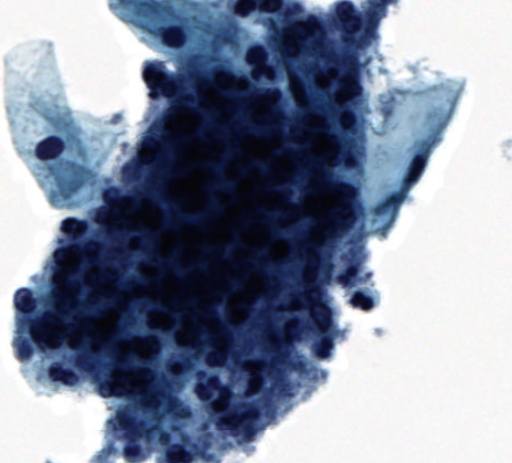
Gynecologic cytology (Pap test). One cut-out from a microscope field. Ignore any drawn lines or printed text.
Read as polymorphonuclear neutrophil(s).